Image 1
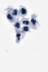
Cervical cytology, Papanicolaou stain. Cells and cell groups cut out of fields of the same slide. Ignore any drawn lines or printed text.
Finding: polymorphonuclear neutrophil(s)
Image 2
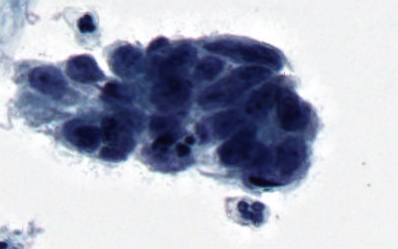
Finding: endocervical adenocarcinoma
Category: epithelial cell abnormality, glandular
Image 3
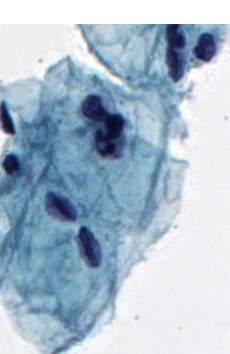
Finding: intermediate squamous cell(s)
Category: normal cellular component
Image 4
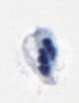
Finding: polymorphonuclear neutrophil(s)
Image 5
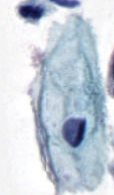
Finding: intermediate squamous cell(s)
Category: normal cellular component